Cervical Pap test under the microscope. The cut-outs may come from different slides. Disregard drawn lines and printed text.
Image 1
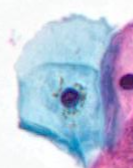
{"finding": "superficial squamous cell(s)", "category": "normal cellular component"}
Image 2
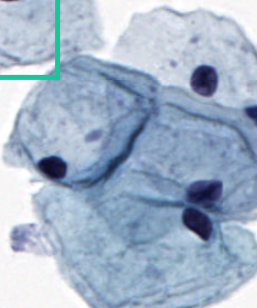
{"finding": "intermediate squamous cell(s)", "category": "normal cellular component"}
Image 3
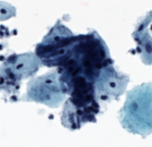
{"finding": "Gardnerella vaginalis", "category": "organism"}